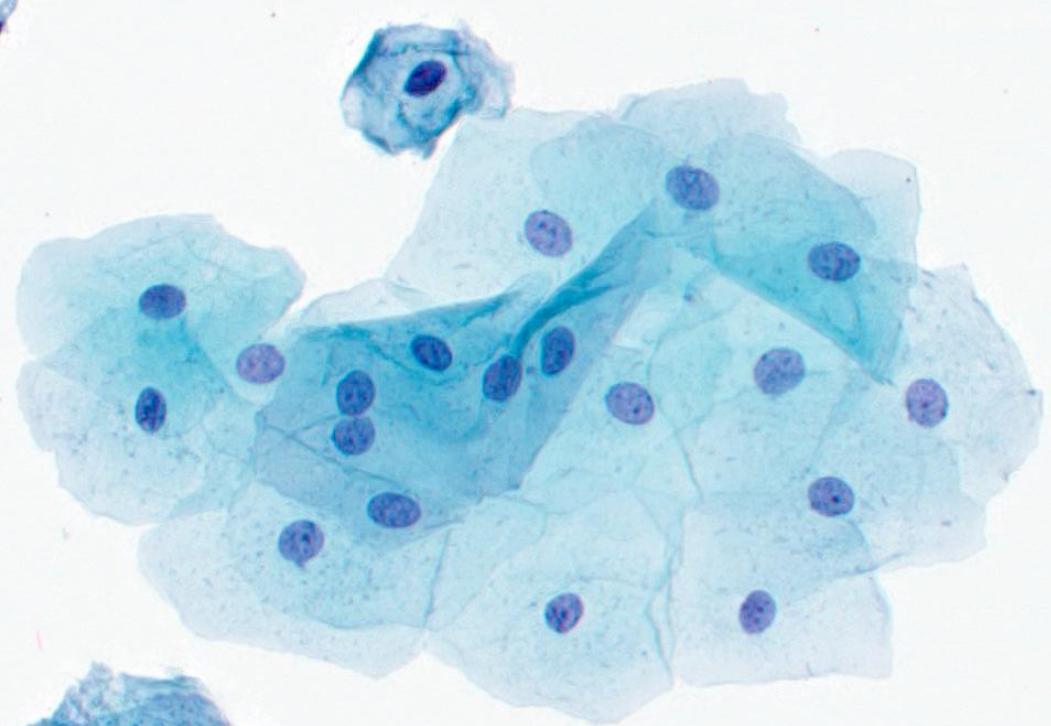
Gynecologic cytology (Pap test).
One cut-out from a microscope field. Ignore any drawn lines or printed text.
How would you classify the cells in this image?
Interpretation: intermediate squamous cell(s).